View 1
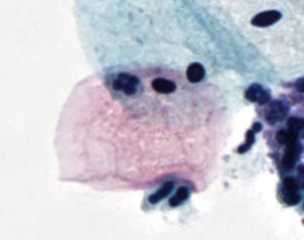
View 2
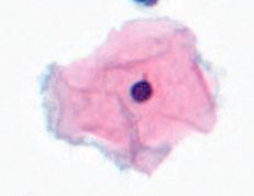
Gynecologic cytology (Pap test).
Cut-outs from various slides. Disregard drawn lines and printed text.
{"view_1": "superficial squamous cell(s)", "view_2": "superficial squamous cell(s)"}